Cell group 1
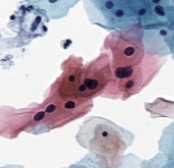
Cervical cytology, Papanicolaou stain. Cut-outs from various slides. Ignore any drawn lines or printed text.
Interpretation: ASC-US.
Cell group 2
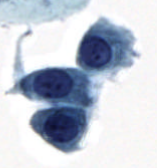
Seen here: high-grade squamous intraepithelial lesion (HSIL) (category: epithelial cell abnormality, squamous).
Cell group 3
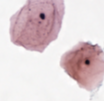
This shows superficial squamous cell(s).
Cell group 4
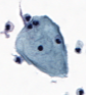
Superficial squamous cell(s).